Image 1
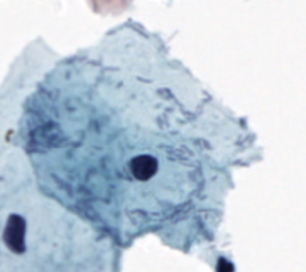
Cervical Pap test under the microscope.
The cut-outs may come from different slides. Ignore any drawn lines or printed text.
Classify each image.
Superficial squamous cell(s).
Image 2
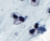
Read as neutrophil(s).
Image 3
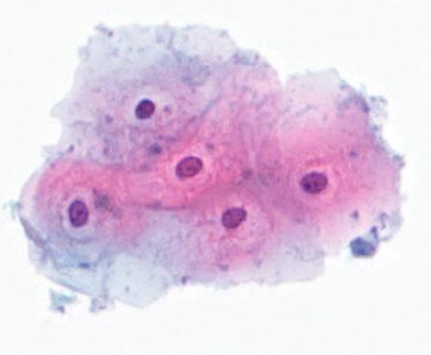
Interpretation: superficial squamous cell(s).
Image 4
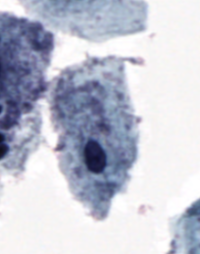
Superficial squamous cell(s). Category: normal cellular component.
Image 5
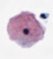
Seen here: superficial squamous cell(s) (category: normal cellular component).